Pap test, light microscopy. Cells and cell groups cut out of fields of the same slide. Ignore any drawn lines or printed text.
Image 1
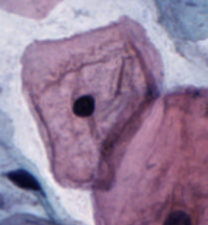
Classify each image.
The finding here is superficial squamous cell(s).
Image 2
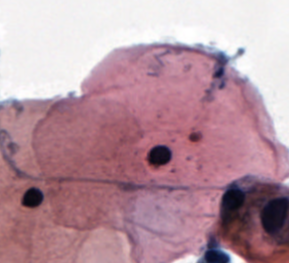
Superficial squamous cell(s). Category: normal cellular component.
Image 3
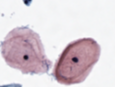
Superficial squamous cell(s). Category: normal cellular component.
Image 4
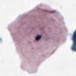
The finding here is superficial squamous cell(s).
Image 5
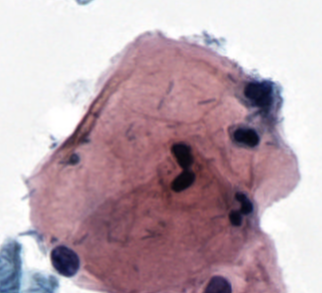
Interpretation: superficial squamous cell(s).